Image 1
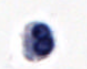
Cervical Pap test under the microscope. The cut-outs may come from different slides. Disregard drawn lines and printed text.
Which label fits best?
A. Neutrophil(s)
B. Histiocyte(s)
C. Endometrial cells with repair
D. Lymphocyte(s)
A. Neutrophil(s)
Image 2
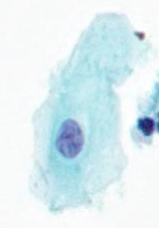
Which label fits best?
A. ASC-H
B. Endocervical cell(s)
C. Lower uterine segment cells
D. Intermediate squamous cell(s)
D. Intermediate squamous cell(s)
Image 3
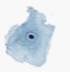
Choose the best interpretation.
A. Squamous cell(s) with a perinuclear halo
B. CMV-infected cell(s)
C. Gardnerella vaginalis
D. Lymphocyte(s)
A. Squamous cell(s) with a perinuclear halo